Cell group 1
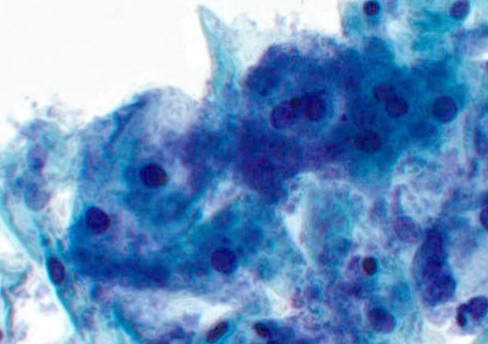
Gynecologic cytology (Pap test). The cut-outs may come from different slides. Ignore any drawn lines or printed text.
Gardnerella vaginalis. Category: organism.
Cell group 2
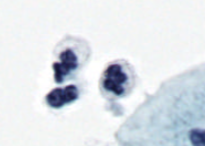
The finding here is neutrophil(s).
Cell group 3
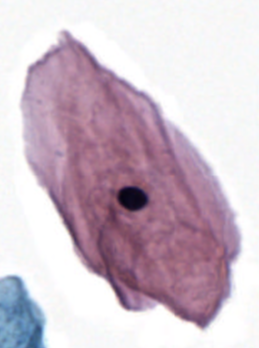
Read as superficial squamous cell(s).
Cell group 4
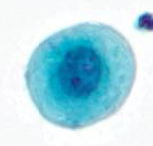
This shows squamous metaplasia.
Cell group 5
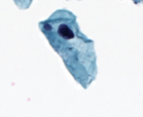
This shows low-grade squamous intraepithelial lesion (LSIL).
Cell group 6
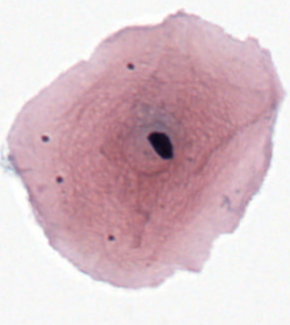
Interpretation: superficial squamous cell(s).